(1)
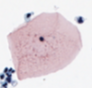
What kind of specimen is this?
Pap test, light microscopy.
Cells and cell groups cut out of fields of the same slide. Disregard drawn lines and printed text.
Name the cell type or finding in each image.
Superficial squamous cell(s). Category: normal cellular component.
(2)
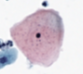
Read as superficial squamous cell(s).